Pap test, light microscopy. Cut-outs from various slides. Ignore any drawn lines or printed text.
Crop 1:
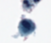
The finding here is parabasal cell(s).
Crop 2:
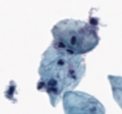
Interpretation: intermediate squamous cell(s).
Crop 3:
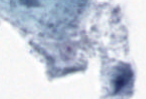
Read as Trichomonas vaginalis.
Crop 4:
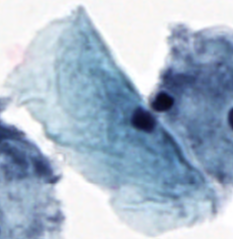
The finding here is superficial squamous cell(s).
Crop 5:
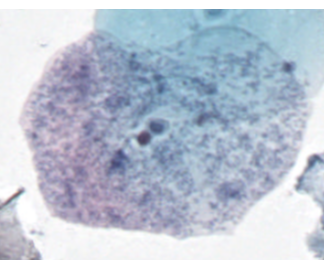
Interpretation: Gardnerella vaginalis (shift in flora suggestive of bacterial vaginosis).
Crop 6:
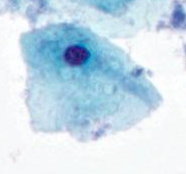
Seen here: Gardnerella vaginalis (shift in flora suggestive of bacterial vaginosis) (category: organism).